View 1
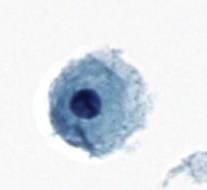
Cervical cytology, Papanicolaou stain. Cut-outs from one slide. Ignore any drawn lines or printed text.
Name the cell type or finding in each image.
This shows intermediate squamous cell(s).
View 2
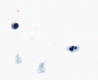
Read as polymorphonuclear neutrophil(s).
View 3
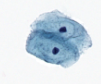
Intermediate squamous cell(s). Category: normal cellular component.
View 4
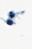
Read as polymorphonuclear neutrophil(s).
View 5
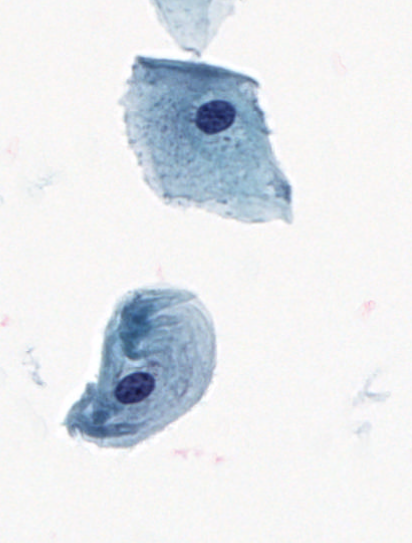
Intermediate squamous cell(s).
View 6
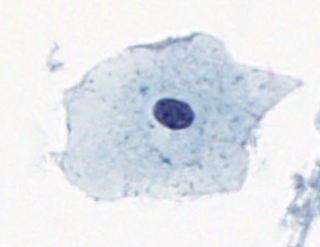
Interpretation: intermediate squamous cell(s).
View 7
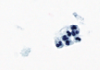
Interpretation: polymorphonuclear neutrophil(s).
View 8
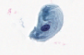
This shows intermediate squamous cell(s).